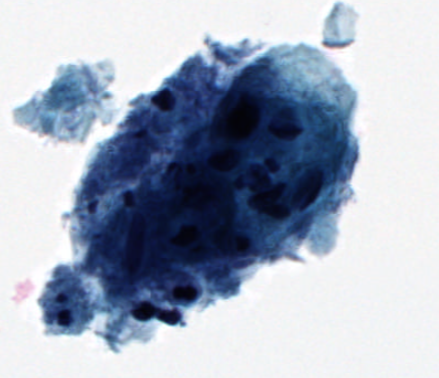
Pap test, light microscopy.
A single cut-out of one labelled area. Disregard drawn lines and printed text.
This shows ASC-H.